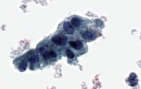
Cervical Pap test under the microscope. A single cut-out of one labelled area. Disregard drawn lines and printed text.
The finding here is HSIL.